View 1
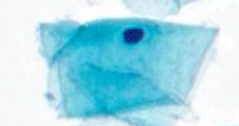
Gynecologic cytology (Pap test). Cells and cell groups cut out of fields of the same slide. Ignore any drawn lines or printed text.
Read as superficial squamous cell(s).
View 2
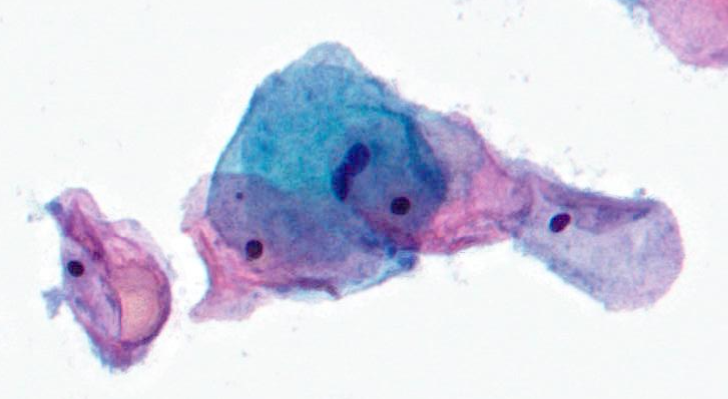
Interpretation: superficial squamous cell(s).
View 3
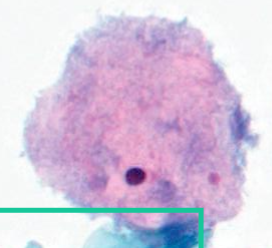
Seen here: superficial squamous cell(s) (category: normal cellular component).
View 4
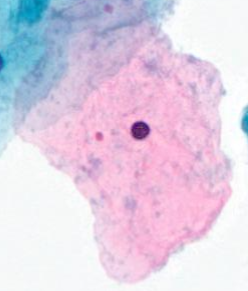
Superficial squamous cell(s).
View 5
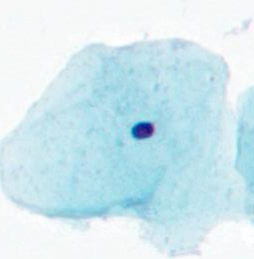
Superficial squamous cell(s). Category: normal cellular component.
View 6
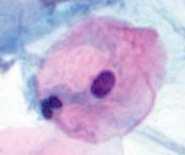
Seen here: superficial squamous cell(s) (category: normal cellular component).
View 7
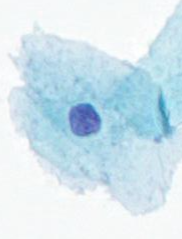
Read as intermediate squamous cell(s).
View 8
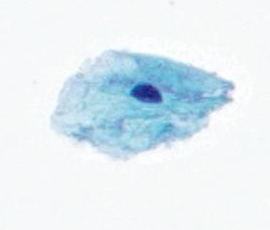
Interpretation: intermediate squamous cell(s).